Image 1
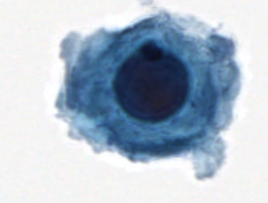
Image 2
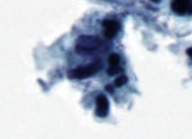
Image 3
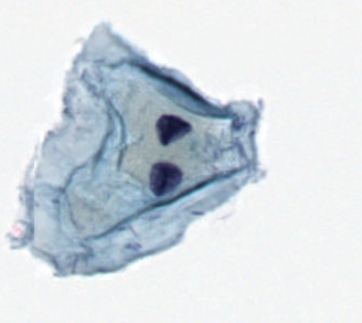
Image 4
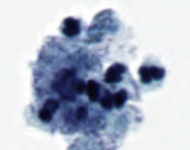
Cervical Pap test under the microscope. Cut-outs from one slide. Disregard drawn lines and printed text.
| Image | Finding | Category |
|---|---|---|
| 1 | LSIL | epithelial cell abnormality, squamous |
| 2 | neutrophil(s) | - |
| 3 | intermediate squamous cell(s) | normal cellular component |
| 4 | neutrophil(s) | - |